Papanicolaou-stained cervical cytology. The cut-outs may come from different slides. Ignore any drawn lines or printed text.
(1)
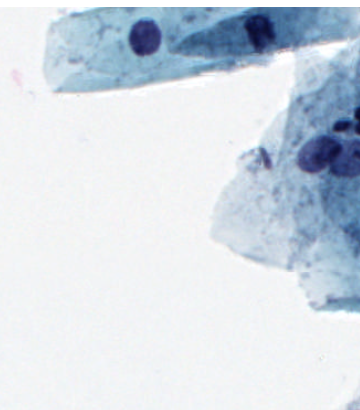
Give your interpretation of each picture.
Read as Candida spp.
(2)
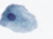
Intermediate squamous cell(s).
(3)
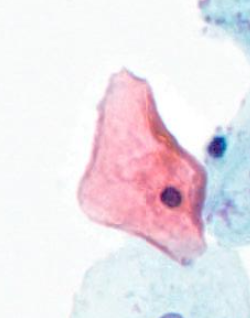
This shows superficial squamous cell(s).
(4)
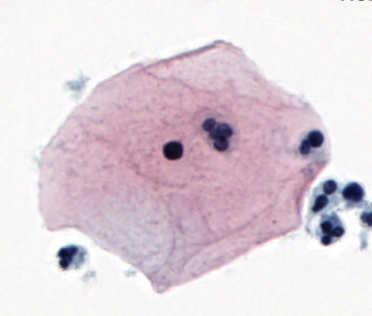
Superficial squamous cell(s).
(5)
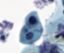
This shows parabasal cell(s).
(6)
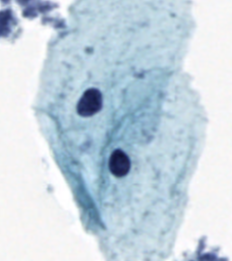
This shows superficial squamous cell(s).
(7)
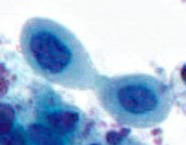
This shows atypical squamous cells, cannot exclude HSIL (ASC-H).
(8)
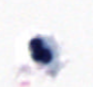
Interpretation: polymorphonuclear neutrophil(s).